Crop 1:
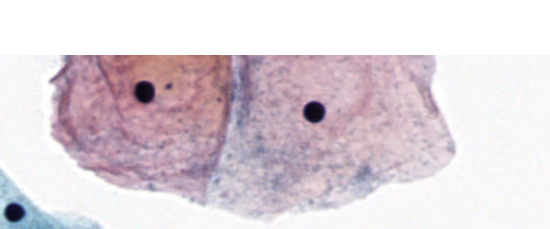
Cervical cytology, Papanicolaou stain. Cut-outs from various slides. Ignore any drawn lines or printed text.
Read as Gardnerella vaginalis (shift in flora suggestive of bacterial vaginosis).
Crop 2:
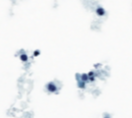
Interpretation: polymorphonuclear neutrophil(s).
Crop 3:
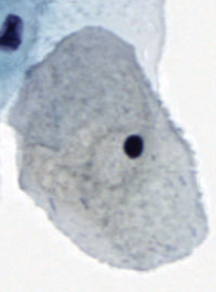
The finding here is superficial squamous cell(s).
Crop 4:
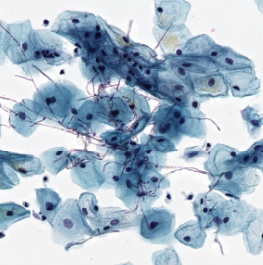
Read as fungal organisms morphologically consistent with Candida spp.
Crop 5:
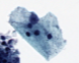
Seen here: Gardnerella vaginalis (shift in flora suggestive of bacterial vaginosis) (category: organism).
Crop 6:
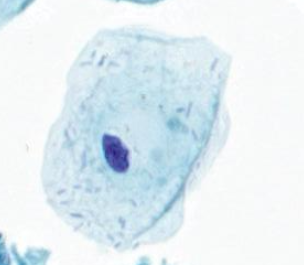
Seen here: superficial squamous cell(s) (category: normal cellular component).